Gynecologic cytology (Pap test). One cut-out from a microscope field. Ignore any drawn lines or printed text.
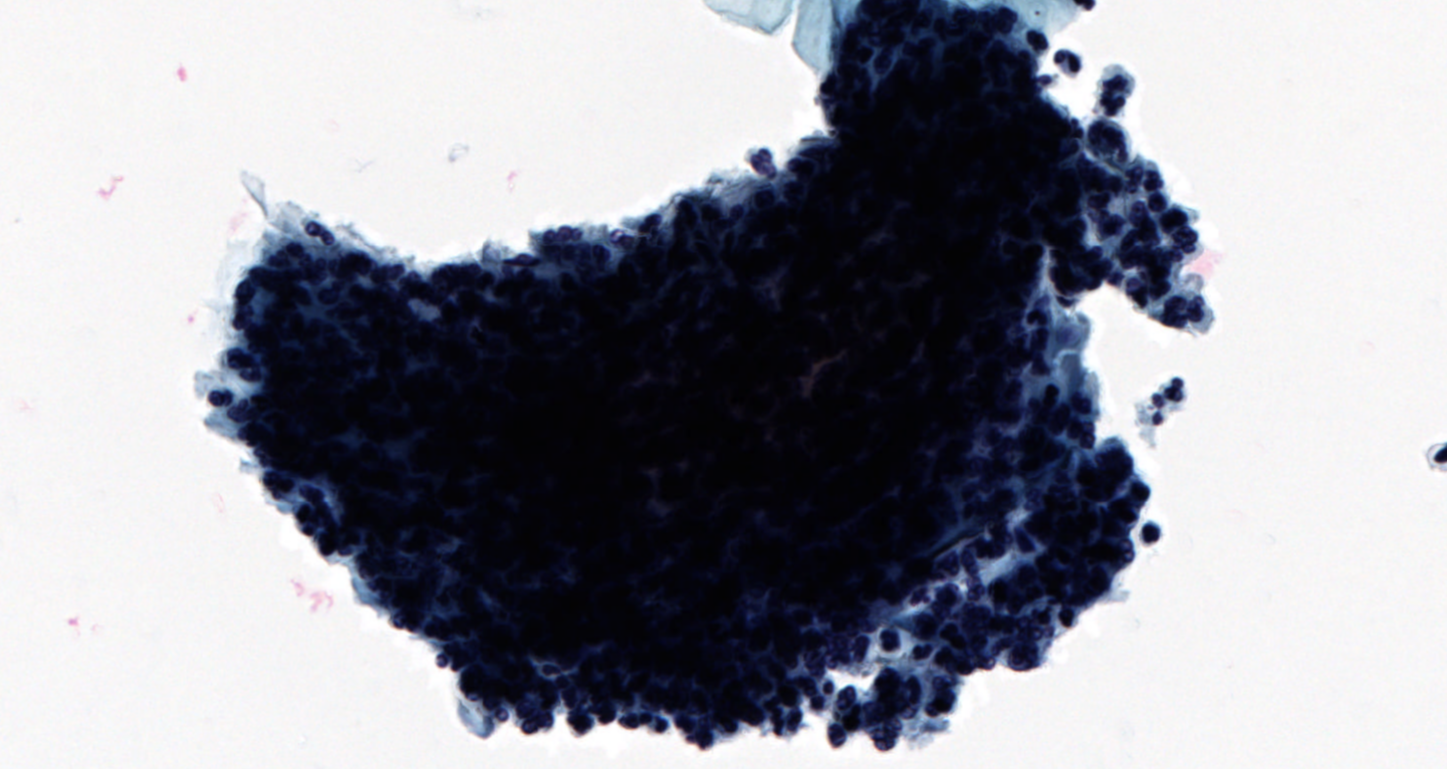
Finding: polymorphonuclear neutrophil(s)